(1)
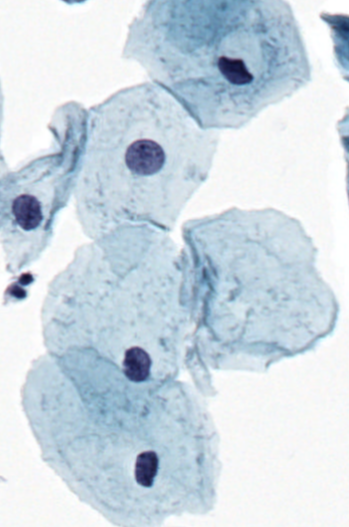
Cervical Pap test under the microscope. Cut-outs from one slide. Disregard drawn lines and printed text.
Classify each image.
Read as intermediate squamous cell(s).
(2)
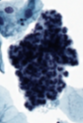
Interpretation: polymorphonuclear neutrophil(s).
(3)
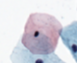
Interpretation: superficial squamous cell(s).
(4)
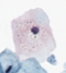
Interpretation: superficial squamous cell(s).